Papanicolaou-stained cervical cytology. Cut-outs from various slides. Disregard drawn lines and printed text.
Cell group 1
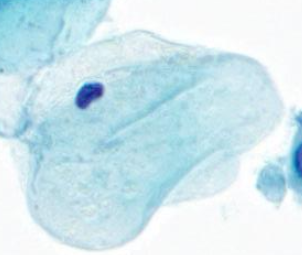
Seen here: superficial squamous cell(s) (category: normal cellular component).
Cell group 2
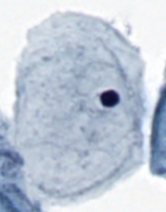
Superficial squamous cell(s). Category: normal cellular component.
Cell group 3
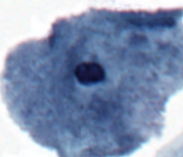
This shows Gardnerella vaginalis (shift in flora suggestive of bacterial vaginosis).